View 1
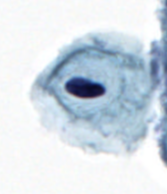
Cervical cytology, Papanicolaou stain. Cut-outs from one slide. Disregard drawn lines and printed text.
Finding: superficial squamous cell(s)
Category: normal cellular component
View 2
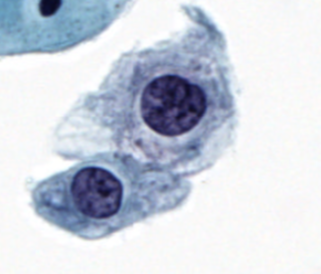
Finding: HSIL
Category: epithelial cell abnormality, squamous
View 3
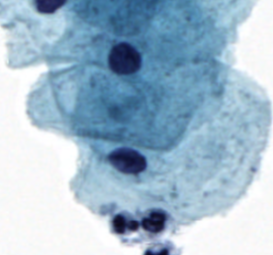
Finding: intermediate squamous cell(s)
Category: normal cellular component
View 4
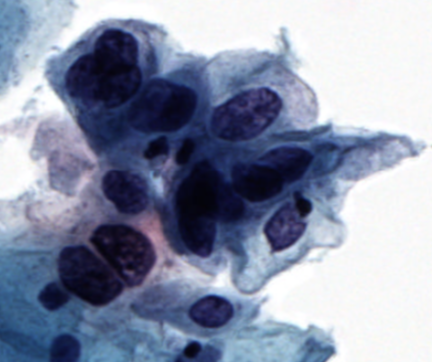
Finding: HSIL
Category: epithelial cell abnormality, squamous